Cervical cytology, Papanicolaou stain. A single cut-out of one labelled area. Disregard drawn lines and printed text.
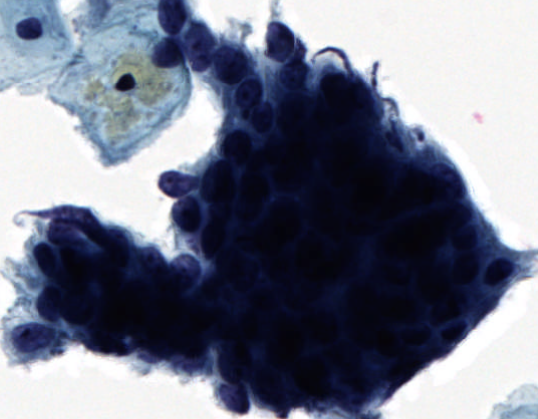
Read as HSIL.